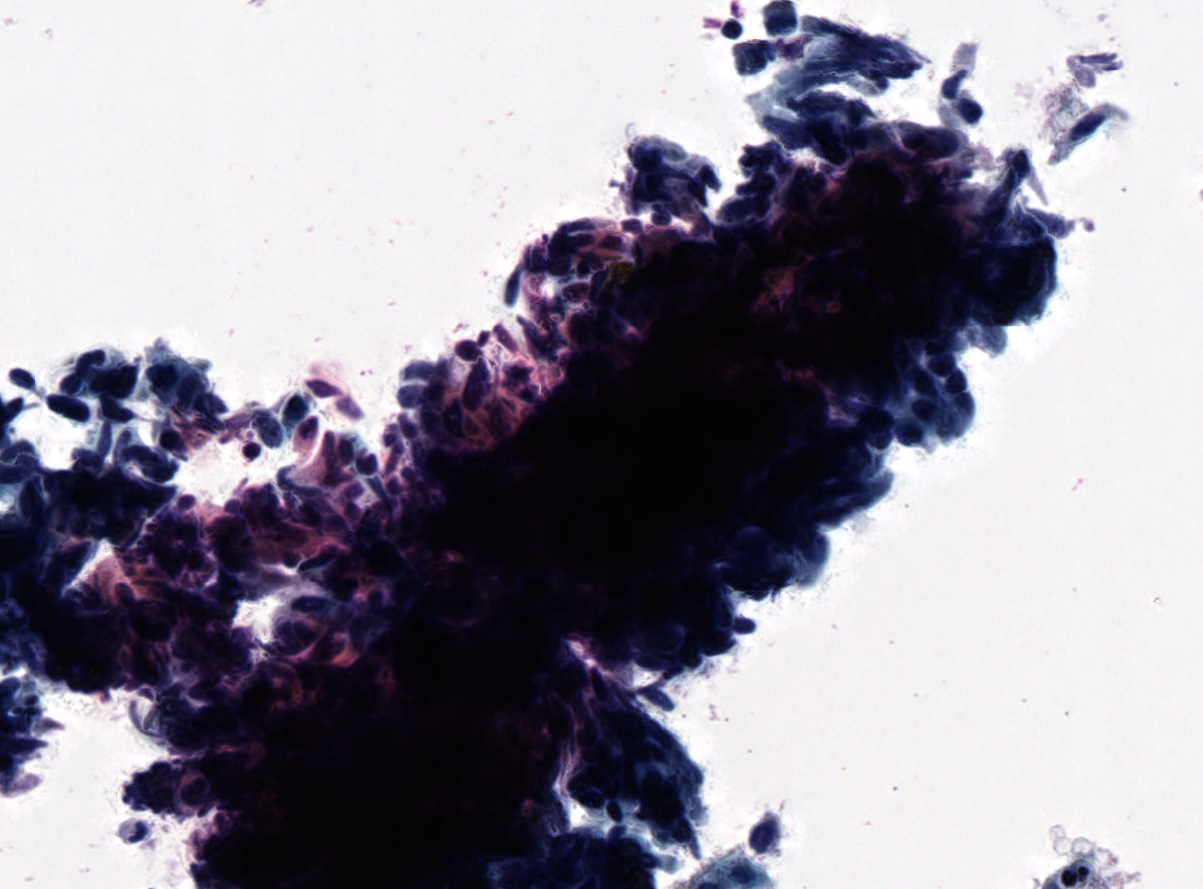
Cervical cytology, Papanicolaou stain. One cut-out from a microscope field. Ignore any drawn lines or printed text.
Seen here: HSIL (category: epithelial cell abnormality, squamous).